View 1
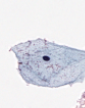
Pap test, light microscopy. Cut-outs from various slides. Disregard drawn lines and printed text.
Intermediate squamous cell(s).
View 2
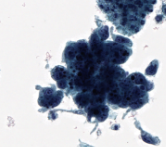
This shows HSIL.